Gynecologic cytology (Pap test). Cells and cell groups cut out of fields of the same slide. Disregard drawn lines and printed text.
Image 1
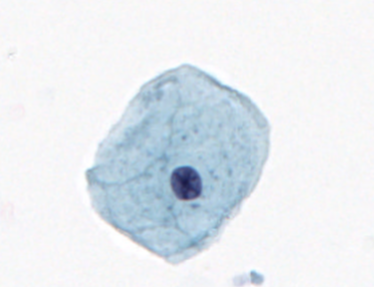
The finding here is intermediate squamous cell(s).
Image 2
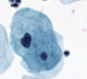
ASC-US.
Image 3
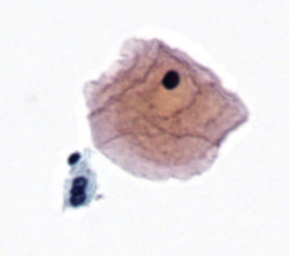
This shows superficial squamous cell(s).
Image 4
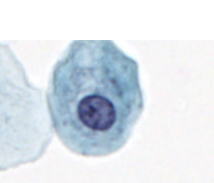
Seen here: squamous metaplasia (category: non-neoplastic finding).
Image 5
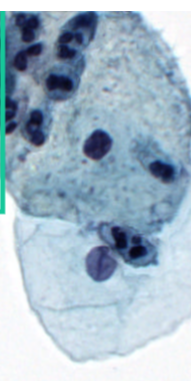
This shows intermediate squamous cell(s).
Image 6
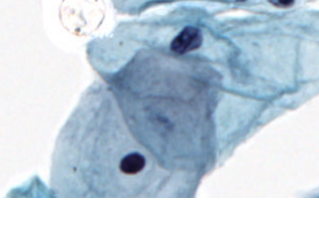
This shows intermediate squamous cell(s).
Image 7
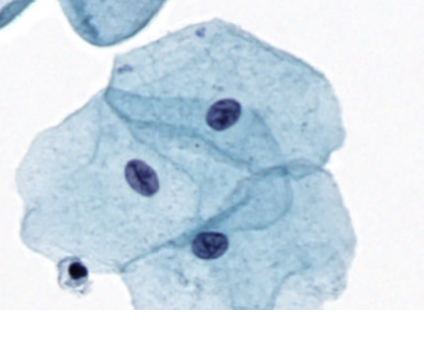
Read as intermediate squamous cell(s).
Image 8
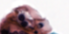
Seen here: LSIL (category: epithelial cell abnormality, squamous).